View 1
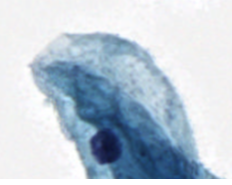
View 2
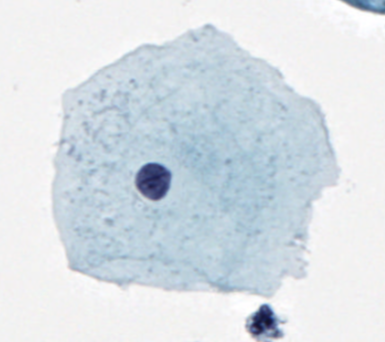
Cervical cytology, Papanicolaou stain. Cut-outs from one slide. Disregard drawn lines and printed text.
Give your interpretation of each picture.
View 1: intermediate squamous cell(s)
View 2: intermediate squamous cell(s)